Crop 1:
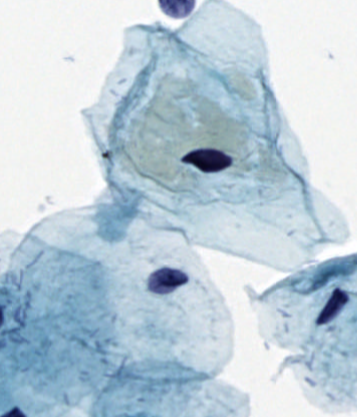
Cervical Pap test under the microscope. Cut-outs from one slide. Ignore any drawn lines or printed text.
Finding: superficial squamous cell(s)
Category: normal cellular component
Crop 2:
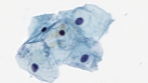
Finding: intermediate squamous cell(s)
Category: normal cellular component
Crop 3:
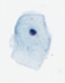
Finding: superficial squamous cell(s)
Category: normal cellular component
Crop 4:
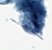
Finding: Candida spp.
Category: organism